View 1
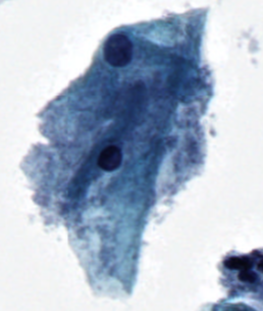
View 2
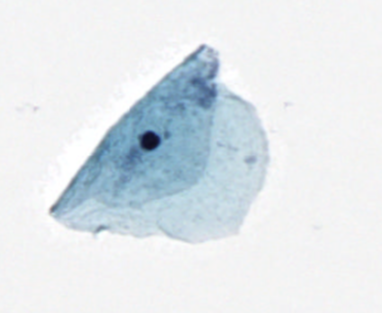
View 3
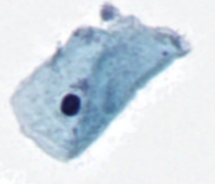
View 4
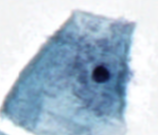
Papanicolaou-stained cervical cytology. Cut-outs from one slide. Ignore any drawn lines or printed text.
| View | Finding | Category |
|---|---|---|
| 1 | Gardnerella vaginalis (shift in flora suggestive of bacterial vaginosis) | organism |
| 2 | superficial squamous cell(s) | normal cellular component |
| 3 | superficial squamous cell(s) | normal cellular component |
| 4 | superficial squamous cell(s) | normal cellular component |